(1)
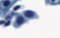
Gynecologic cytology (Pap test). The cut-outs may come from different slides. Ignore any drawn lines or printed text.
Seen here: squamous metaplasia (category: non-neoplastic finding).
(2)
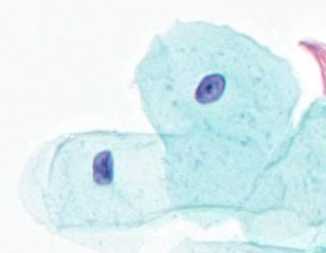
This shows intermediate squamous cell(s).
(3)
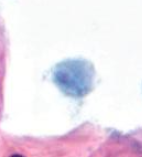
Interpretation: Trichomonas vaginalis.
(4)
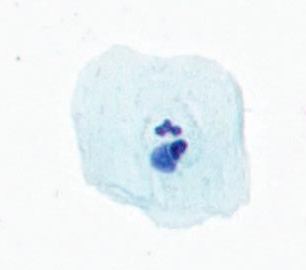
The finding here is intermediate squamous cell(s).
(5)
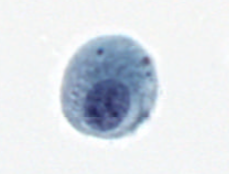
Seen here: squamous metaplasia (category: non-neoplastic finding).
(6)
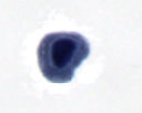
The finding here is basal cell(s).
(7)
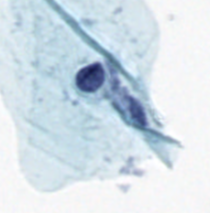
Interpretation: intermediate squamous cell(s).
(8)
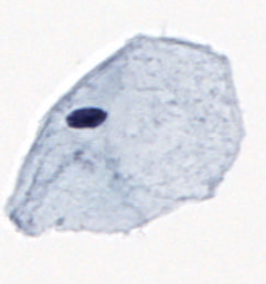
Interpretation: intermediate squamous cell(s).